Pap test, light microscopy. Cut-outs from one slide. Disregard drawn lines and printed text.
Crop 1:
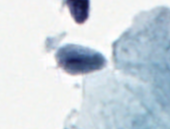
Read as Trichomonas vaginalis.
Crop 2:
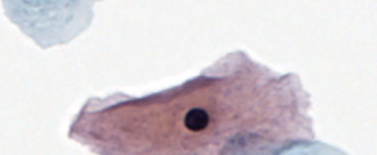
Interpretation: superficial squamous cell(s).